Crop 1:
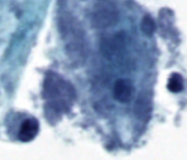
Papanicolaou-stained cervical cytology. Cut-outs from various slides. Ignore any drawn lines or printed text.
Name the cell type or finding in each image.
Gardnerella vaginalis (shift in flora suggestive of bacterial vaginosis).
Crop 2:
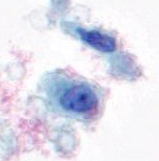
High-grade squamous intraepithelial lesion (HSIL).
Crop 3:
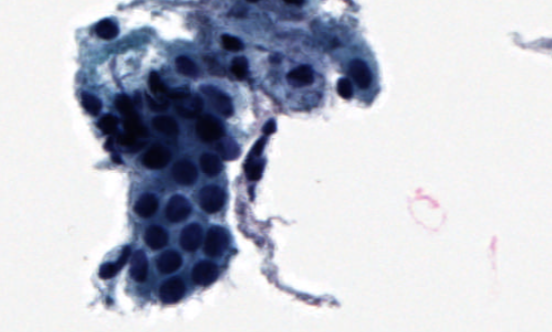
Interpretation: endocervical cell(s).
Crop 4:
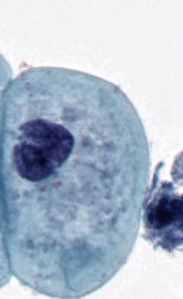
ASC-US.
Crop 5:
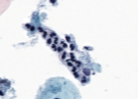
Read as neutrophil(s).
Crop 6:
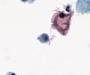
Trichomonas vaginalis.